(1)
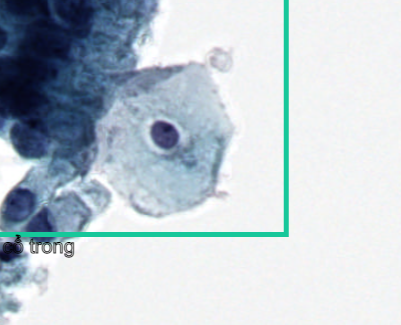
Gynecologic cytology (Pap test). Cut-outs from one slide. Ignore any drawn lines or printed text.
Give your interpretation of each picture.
Intermediate squamous cell(s).
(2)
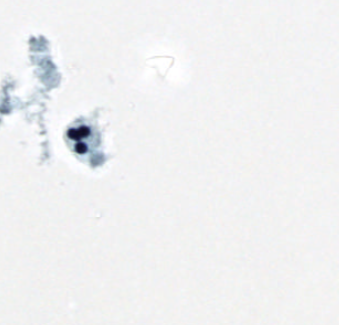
Read as neutrophil(s).
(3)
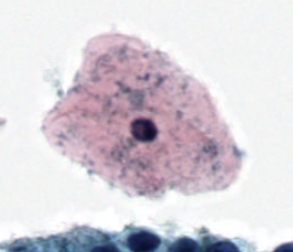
The finding here is superficial squamous cell(s).
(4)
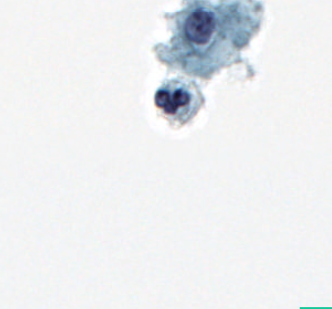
Neutrophil(s).
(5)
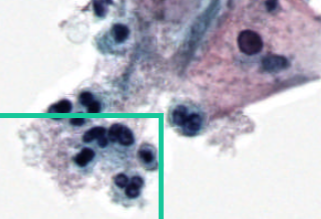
Read as neutrophil(s).
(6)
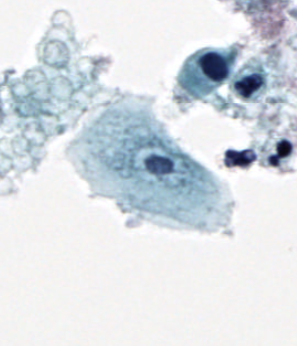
This shows intermediate squamous cell(s).
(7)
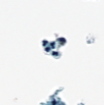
Neutrophil(s).
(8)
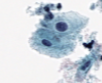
Interpretation: intermediate squamous cell(s).